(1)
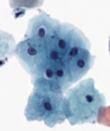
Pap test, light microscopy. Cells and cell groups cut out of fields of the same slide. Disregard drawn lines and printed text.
Seen here: intermediate squamous cell(s) (category: normal cellular component).
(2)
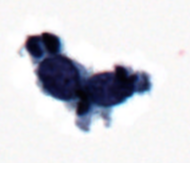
High-grade squamous intraepithelial lesion (HSIL). Category: epithelial cell abnormality, squamous.